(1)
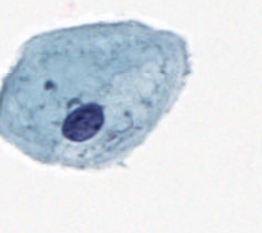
Cervical Pap test under the microscope.
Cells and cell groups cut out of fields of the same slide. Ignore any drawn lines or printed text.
{"finding": "intermediate squamous cell(s)", "category": "normal cellular component"}
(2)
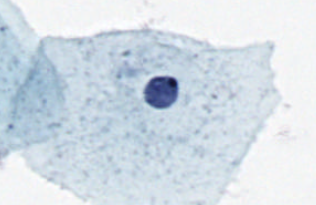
{"finding": "intermediate squamous cell(s)", "category": "normal cellular component"}